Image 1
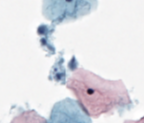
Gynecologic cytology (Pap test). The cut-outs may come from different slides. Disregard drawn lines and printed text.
Finding: fungal organisms morphologically consistent with Candida spp.
Category: organism
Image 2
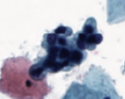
Finding: atypical endocervical cells, NOS
Category: epithelial cell abnormality, glandular
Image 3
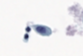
Finding: squamous metaplasia
Category: non-neoplastic finding
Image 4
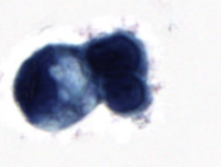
Finding: adenocarcinoma, NOS
Category: epithelial cell abnormality, glandular
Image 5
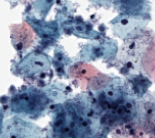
Finding: Gardnerella vaginalis (shift in flora suggestive of bacterial vaginosis)
Category: organism
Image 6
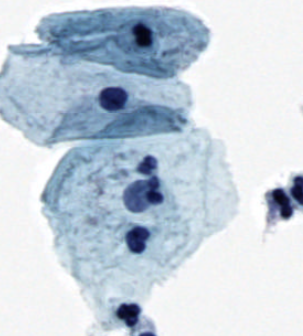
Finding: intermediate squamous cell(s)
Category: normal cellular component
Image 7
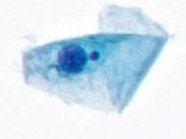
Finding: intermediate squamous cell(s)
Category: normal cellular component
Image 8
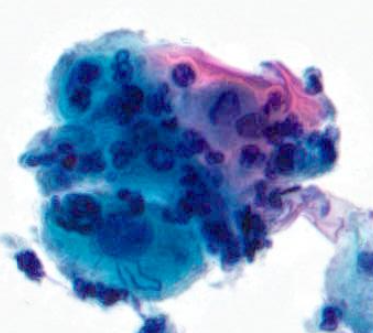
Finding: squamous cell(s) with repair
Category: non-neoplastic finding